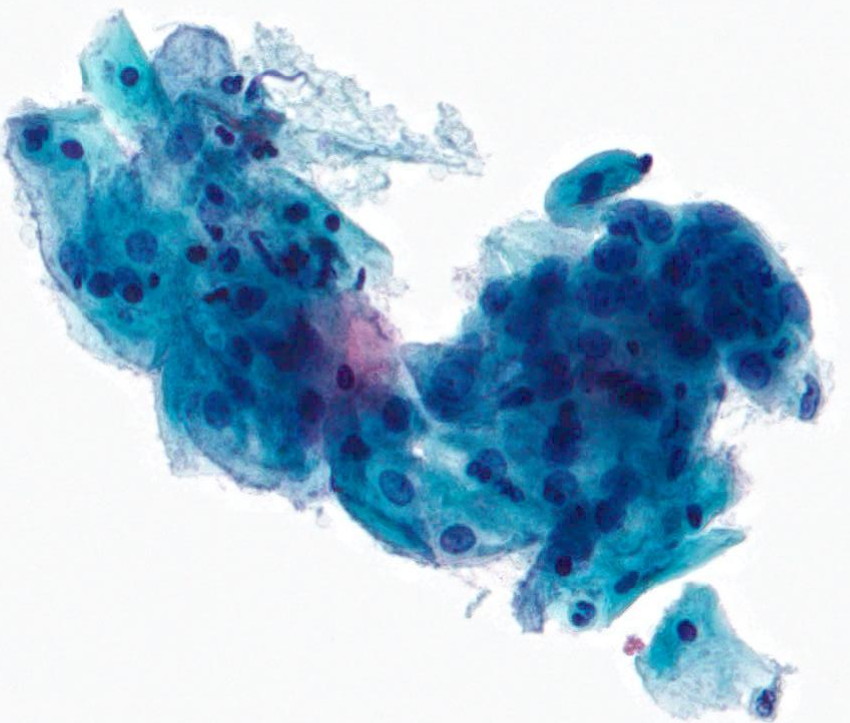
Cervical cytology, Papanicolaou stain.
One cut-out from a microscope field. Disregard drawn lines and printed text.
Finding: intermediate squamous cell(s)
Category: normal cellular component